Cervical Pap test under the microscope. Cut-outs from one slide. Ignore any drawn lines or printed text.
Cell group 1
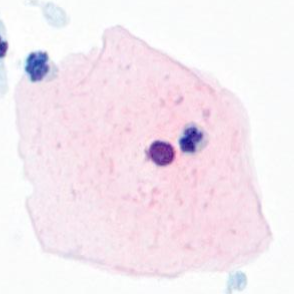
The finding here is superficial squamous cell(s).
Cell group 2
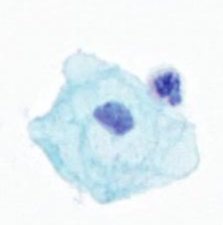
This shows intermediate squamous cell(s).
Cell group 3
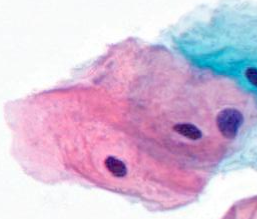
Read as superficial squamous cell(s).